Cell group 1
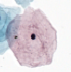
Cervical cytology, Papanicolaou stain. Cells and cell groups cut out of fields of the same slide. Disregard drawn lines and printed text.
Finding: superficial squamous cell(s)
Category: normal cellular component
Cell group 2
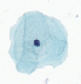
Finding: superficial squamous cell(s)
Category: normal cellular component
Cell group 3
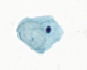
Finding: intermediate squamous cell(s)
Category: normal cellular component
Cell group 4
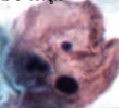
Finding: low-grade squamous intraepithelial lesion (LSIL)
Category: epithelial cell abnormality, squamous
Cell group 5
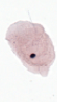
Finding: superficial squamous cell(s)
Category: normal cellular component
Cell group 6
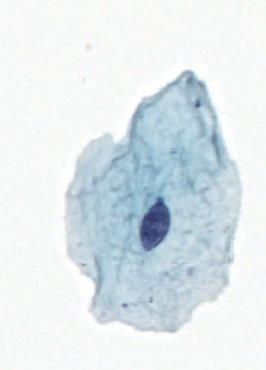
Finding: intermediate squamous cell(s)
Category: normal cellular component